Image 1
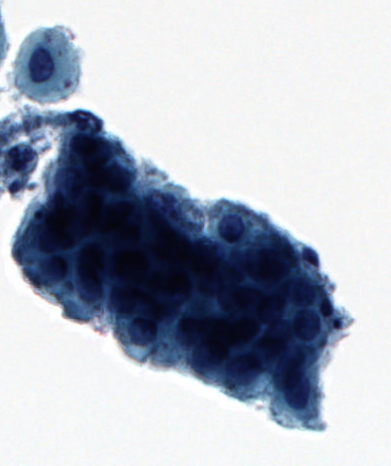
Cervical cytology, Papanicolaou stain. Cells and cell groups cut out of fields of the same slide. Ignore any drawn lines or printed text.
The finding here is parabasal cell(s).
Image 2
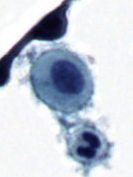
Parabasal cell(s).